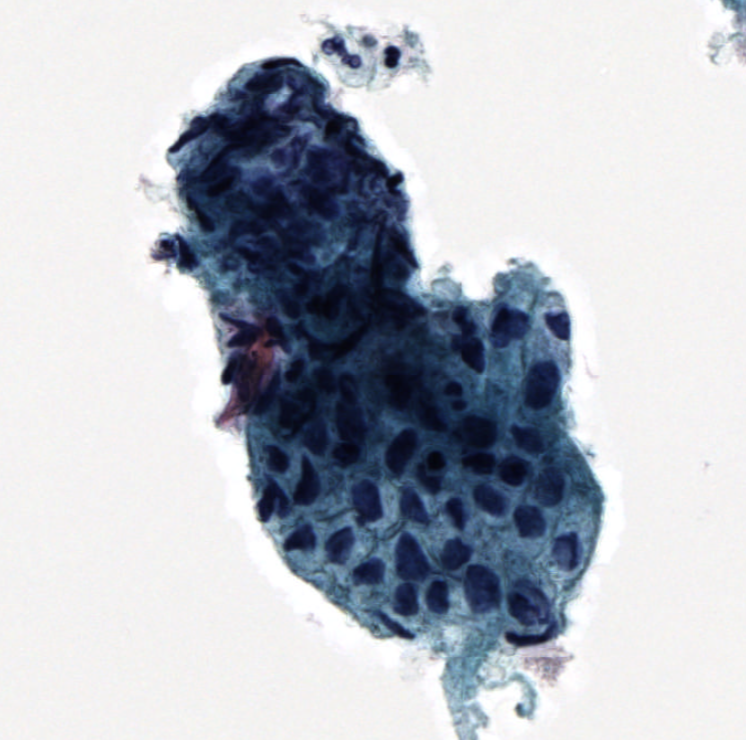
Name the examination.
Papanicolaou-stained cervical cytology.
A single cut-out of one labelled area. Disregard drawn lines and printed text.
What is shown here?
Endocervical cell(s). Category: normal cellular component.